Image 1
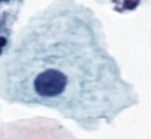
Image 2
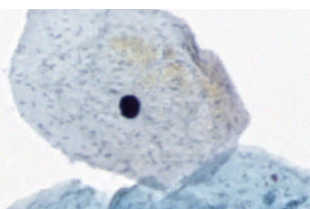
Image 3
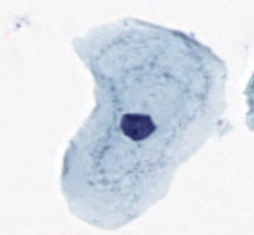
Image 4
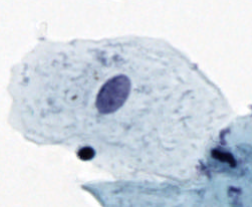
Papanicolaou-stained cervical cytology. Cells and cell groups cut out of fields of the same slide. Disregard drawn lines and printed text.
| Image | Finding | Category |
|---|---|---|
| 1 | intermediate squamous cell(s) | normal cellular component |
| 2 | superficial squamous cell(s) | normal cellular component |
| 3 | intermediate squamous cell(s) | normal cellular component |
| 4 | intermediate squamous cell(s) | normal cellular component |